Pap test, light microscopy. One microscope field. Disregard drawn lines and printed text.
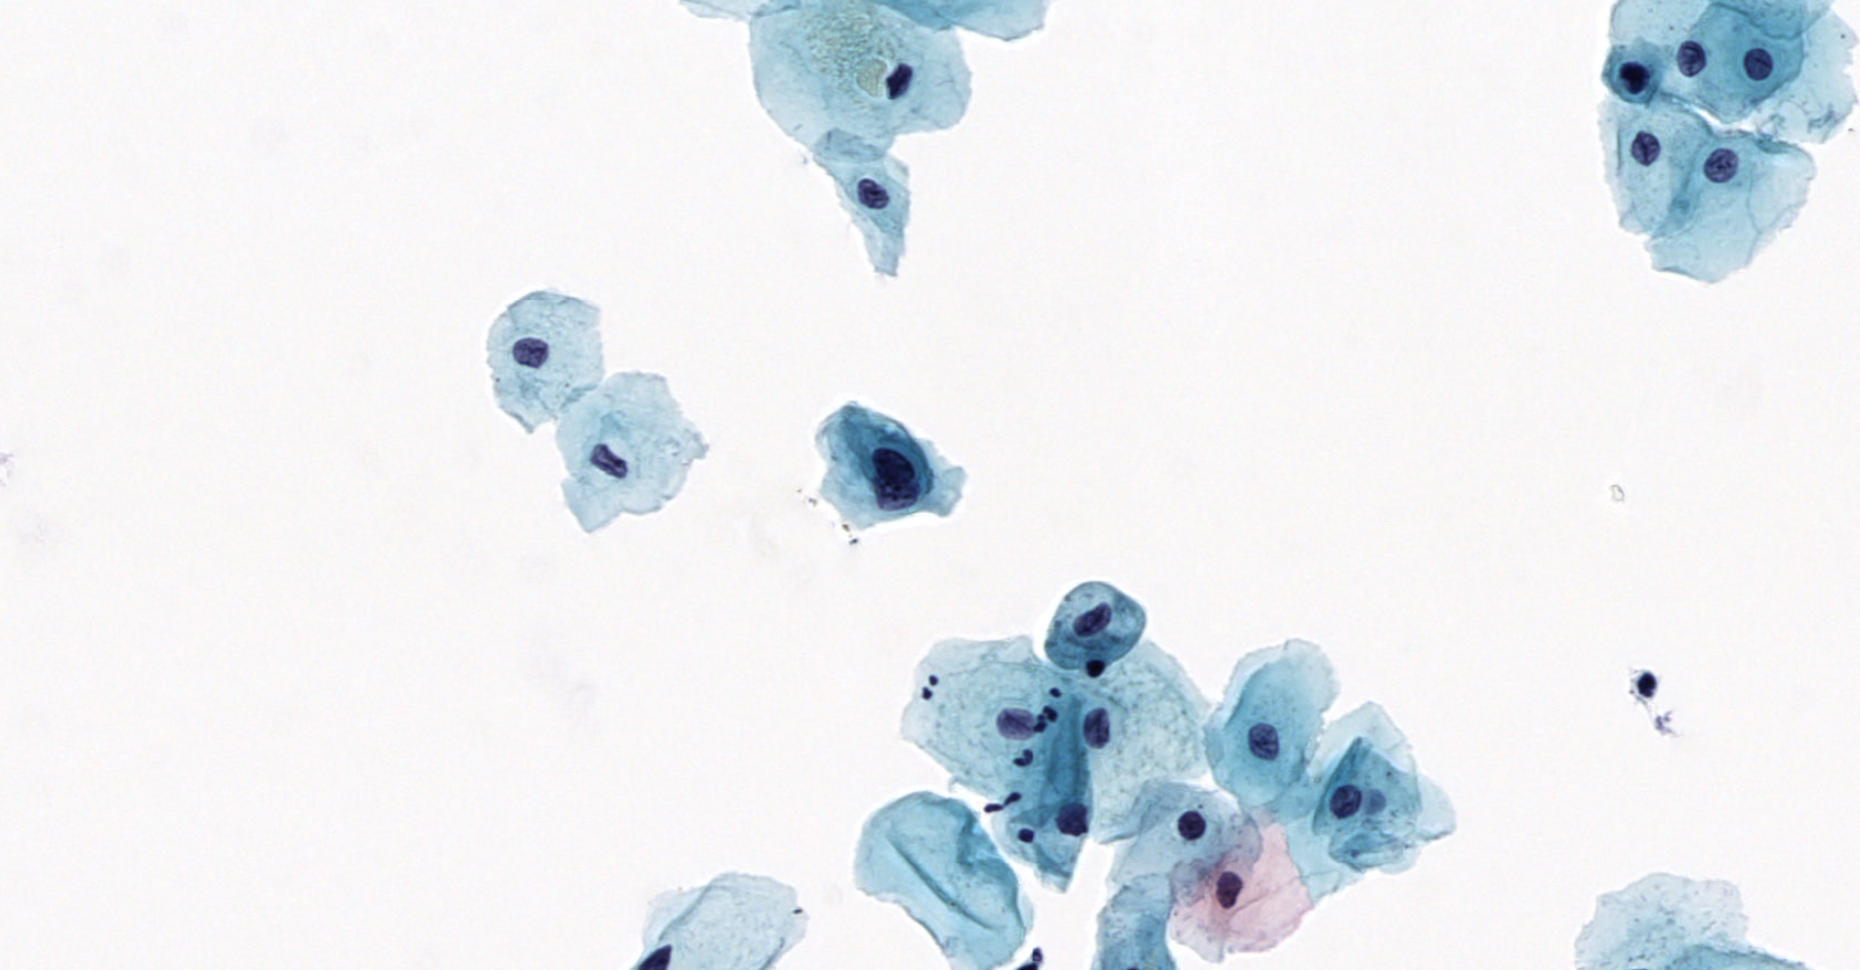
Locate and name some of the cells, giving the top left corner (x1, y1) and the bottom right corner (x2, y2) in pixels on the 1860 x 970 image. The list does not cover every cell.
Atypical squamous cells of undetermined significance (ASC-US) at x1=772, y1=374, x2=1075, y2=582